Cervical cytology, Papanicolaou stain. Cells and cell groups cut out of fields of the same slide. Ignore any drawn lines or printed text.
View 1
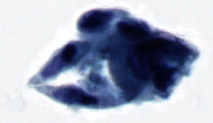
Interpretation: squamous metaplasia.
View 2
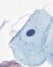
Seen here: intermediate squamous cell(s) (category: normal cellular component).
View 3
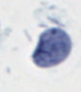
The finding here is lymphocyte(s).
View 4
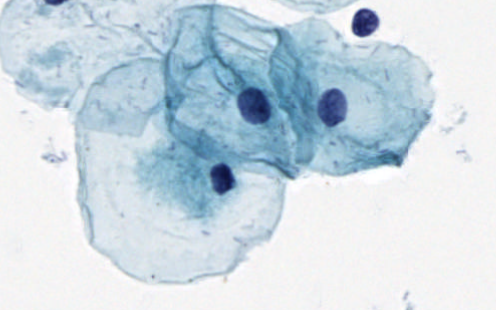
This shows intermediate squamous cell(s).
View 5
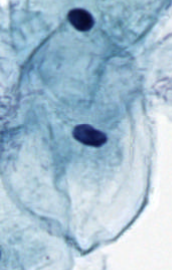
This shows superficial squamous cell(s).